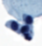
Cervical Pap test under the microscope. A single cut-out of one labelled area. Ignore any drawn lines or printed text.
{"finding": "endocervical cell(s)", "category": "normal cellular component"}